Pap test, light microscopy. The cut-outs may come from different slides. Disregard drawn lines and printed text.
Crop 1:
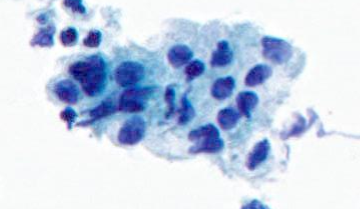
The finding here is endocervical cell(s).
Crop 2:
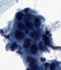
Interpretation: HSIL.
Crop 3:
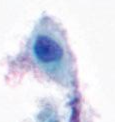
Squamous metaplasia.
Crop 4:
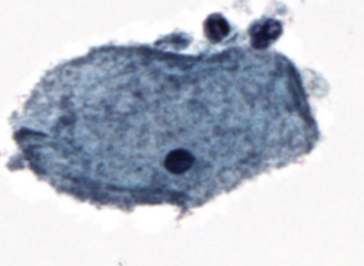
Superficial squamous cell(s).
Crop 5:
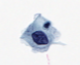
The finding here is LSIL.
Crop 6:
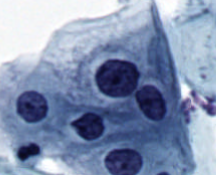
Seen here: parabasal cell(s) (category: normal cellular component).